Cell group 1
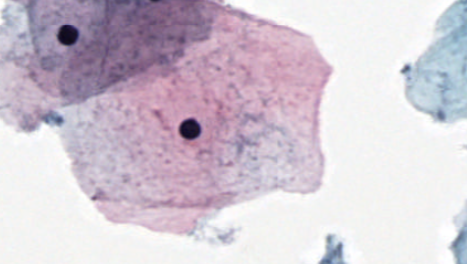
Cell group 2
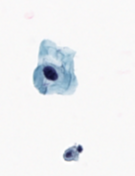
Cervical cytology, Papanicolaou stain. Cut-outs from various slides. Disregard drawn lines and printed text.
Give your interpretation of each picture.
Cell group 1: superficial squamous cell(s)
Cell group 2: LSIL